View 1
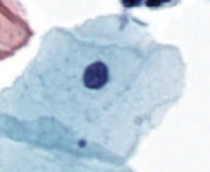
Papanicolaou-stained cervical cytology.
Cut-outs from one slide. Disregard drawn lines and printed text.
Intermediate squamous cell(s).
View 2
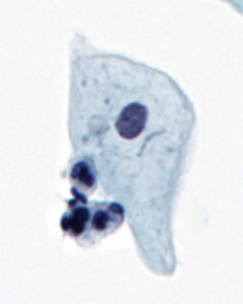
Intermediate squamous cell(s). Category: normal cellular component.
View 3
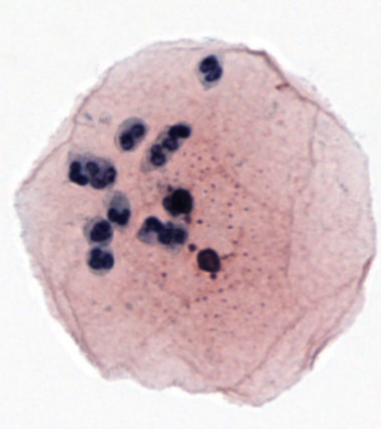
Superficial squamous cell(s). Category: normal cellular component.
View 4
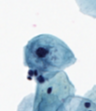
The finding here is ASC-US.
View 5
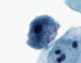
The finding here is ASC-US.